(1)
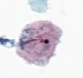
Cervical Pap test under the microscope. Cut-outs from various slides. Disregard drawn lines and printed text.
{"finding": "Gardnerella vaginalis", "category": "organism"}
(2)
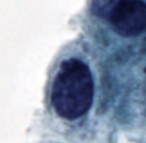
{"finding": "HSIL", "category": "epithelial cell abnormality, squamous"}
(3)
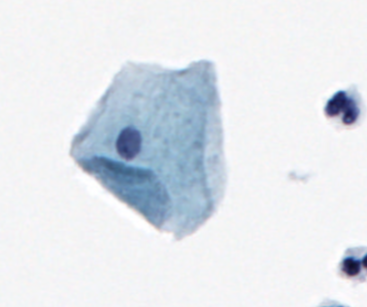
{"finding": "intermediate squamous cell(s)", "category": "normal cellular component"}